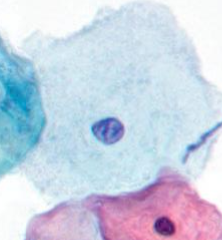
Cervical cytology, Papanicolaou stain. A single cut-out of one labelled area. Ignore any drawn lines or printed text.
{"finding": "intermediate squamous cell(s)", "category": "normal cellular component"}